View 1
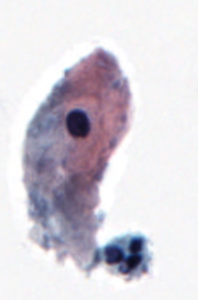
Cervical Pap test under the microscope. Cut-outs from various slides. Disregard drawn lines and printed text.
{"finding": "superficial squamous cell(s)", "category": "normal cellular component"}
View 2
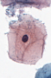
{"finding": "superficial squamous cell(s)", "category": "normal cellular component"}
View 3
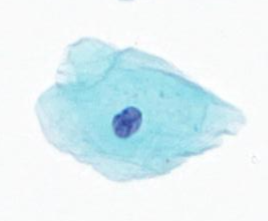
{"finding": "intermediate squamous cell(s)", "category": "normal cellular component"}
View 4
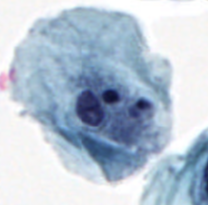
{"finding": "superficial squamous cell(s)", "category": "normal cellular component"}
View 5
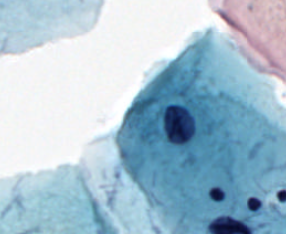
{"finding": "intermediate squamous cell(s)", "category": "normal cellular component"}
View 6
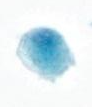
{"finding": "Trichomonas vaginalis", "category": "organism"}